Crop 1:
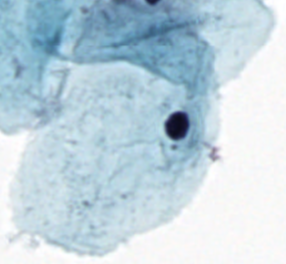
Gynecologic cytology (Pap test).
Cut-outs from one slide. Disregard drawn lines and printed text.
The finding here is superficial squamous cell(s).
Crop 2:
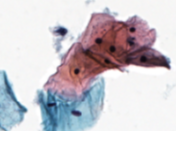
Seen here: superficial squamous cell(s) (category: normal cellular component).
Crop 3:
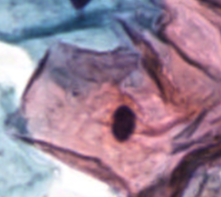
The finding here is superficial squamous cell(s).
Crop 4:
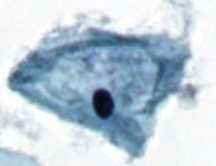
Seen here: superficial squamous cell(s) (category: normal cellular component).
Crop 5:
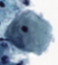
Gardnerella vaginalis. Category: organism.
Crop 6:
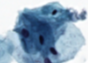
Gardnerella vaginalis.
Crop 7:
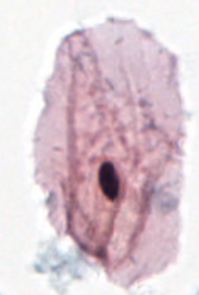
Superficial squamous cell(s). Category: normal cellular component.
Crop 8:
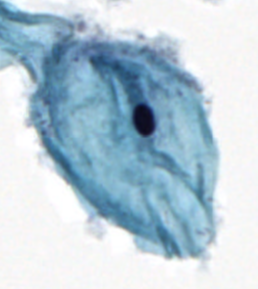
Read as superficial squamous cell(s).